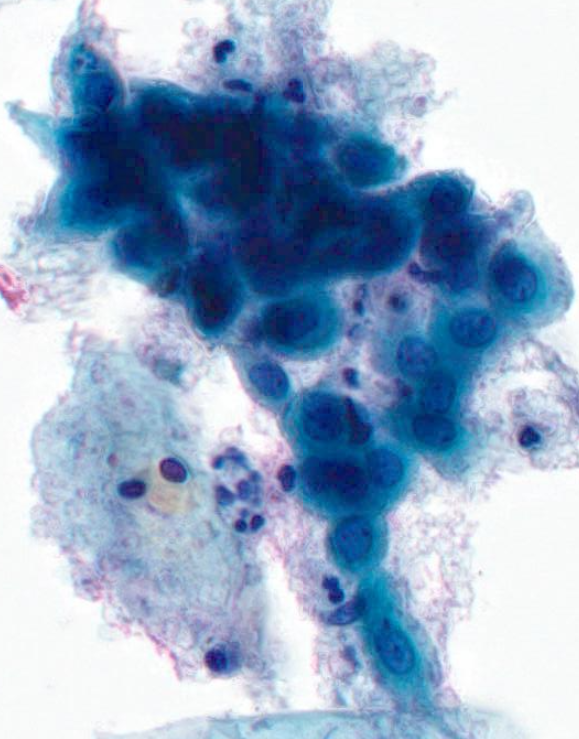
Cervical Pap test under the microscope.
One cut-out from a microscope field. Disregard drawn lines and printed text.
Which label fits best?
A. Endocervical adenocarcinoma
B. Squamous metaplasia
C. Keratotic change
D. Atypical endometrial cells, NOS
B. Squamous metaplasia